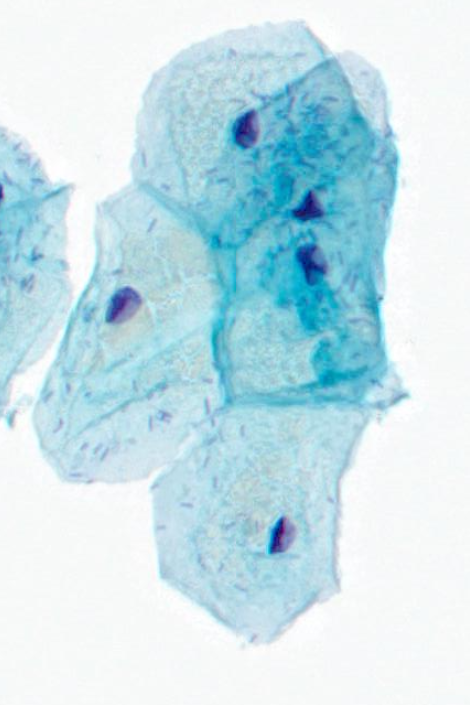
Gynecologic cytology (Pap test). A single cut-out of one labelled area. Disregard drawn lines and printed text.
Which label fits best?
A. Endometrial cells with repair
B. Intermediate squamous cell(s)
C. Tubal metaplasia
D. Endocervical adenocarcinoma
B. Intermediate squamous cell(s)